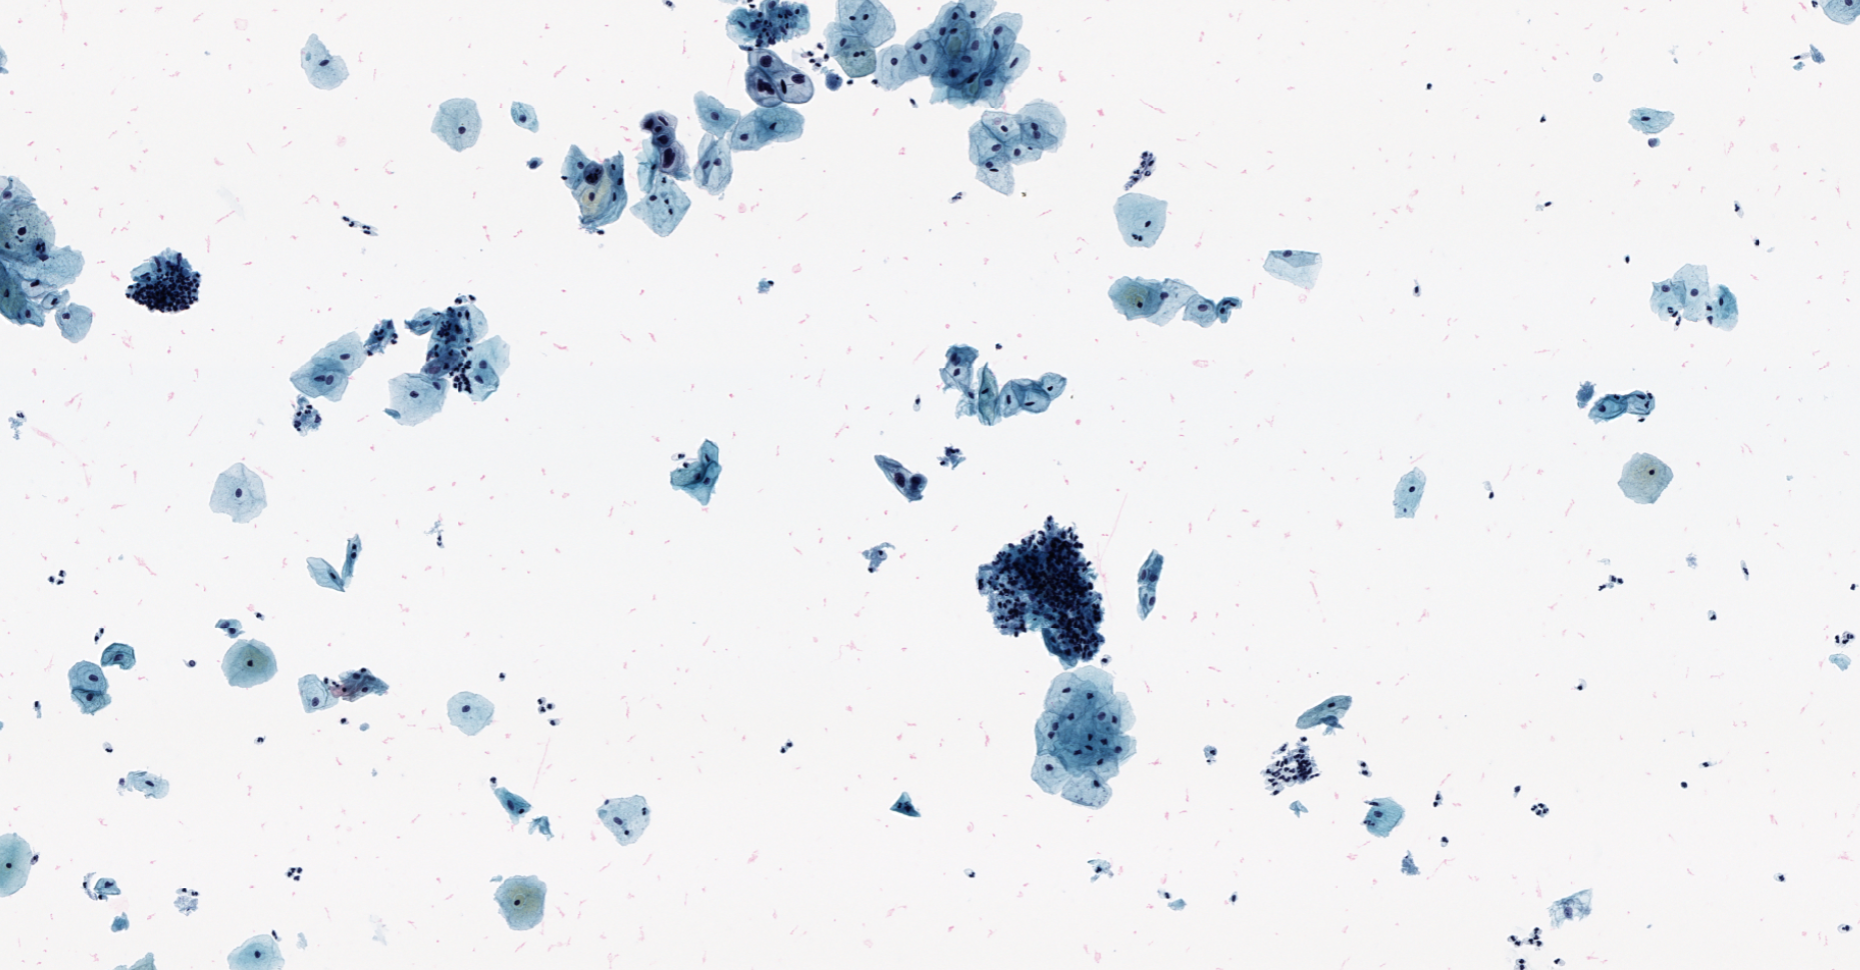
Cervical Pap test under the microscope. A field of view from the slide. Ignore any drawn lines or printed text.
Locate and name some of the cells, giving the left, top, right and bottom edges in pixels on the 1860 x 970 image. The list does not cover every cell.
HSIL at left=639, top=110, right=693, bottom=179
HSIL at left=859, top=447, right=950, bottom=502